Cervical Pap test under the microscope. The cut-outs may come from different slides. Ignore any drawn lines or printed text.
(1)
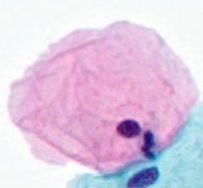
Finding: superficial squamous cell(s)
Category: normal cellular component
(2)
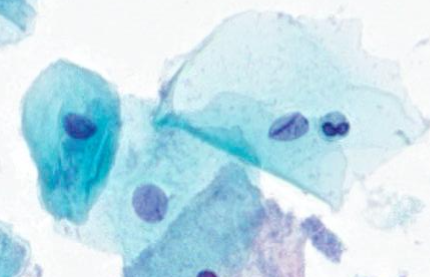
Finding: intermediate squamous cell(s)
Category: normal cellular component
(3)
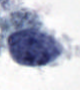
Finding: histiocyte(s)
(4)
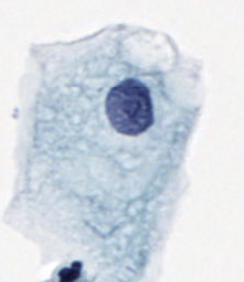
Finding: intermediate squamous cell(s)
Category: normal cellular component
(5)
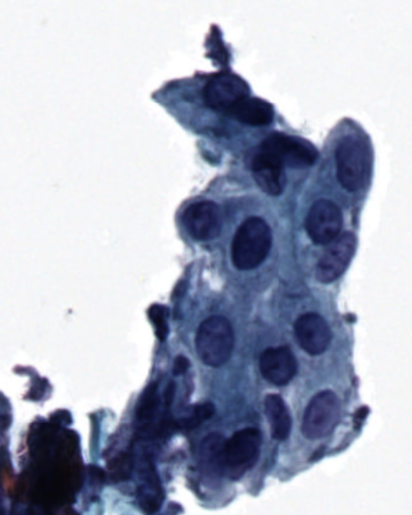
Finding: squamous metaplasia
Category: non-neoplastic finding
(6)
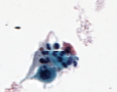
Finding: high-grade squamous intraepithelial lesion (HSIL)
Category: epithelial cell abnormality, squamous
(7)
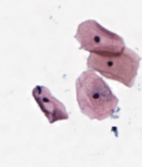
Finding: superficial squamous cell(s)
Category: normal cellular component
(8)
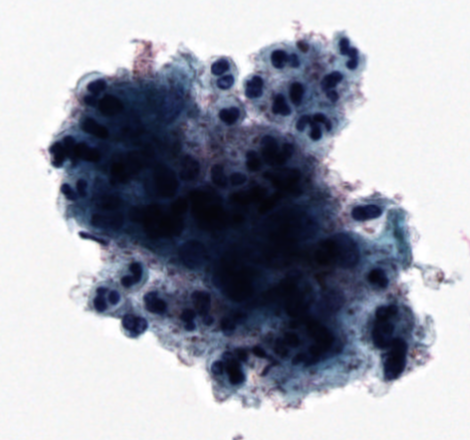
Finding: neutrophil(s)